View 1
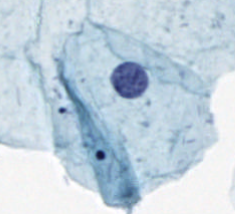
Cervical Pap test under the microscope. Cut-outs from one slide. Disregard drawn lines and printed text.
Finding: intermediate squamous cell(s)
Category: normal cellular component
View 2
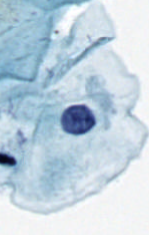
Finding: intermediate squamous cell(s)
Category: normal cellular component
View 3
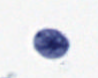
Finding: lymphocyte(s)
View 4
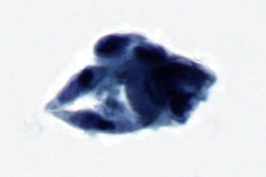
Finding: squamous metaplasia
Category: non-neoplastic finding
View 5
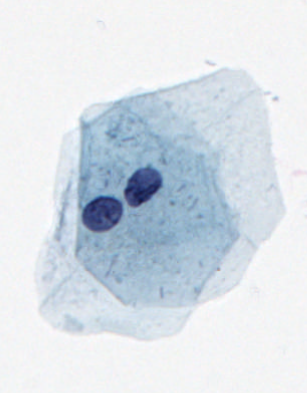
Finding: intermediate squamous cell(s)
Category: normal cellular component